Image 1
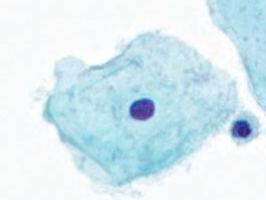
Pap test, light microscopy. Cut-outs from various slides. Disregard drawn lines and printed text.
Read as superficial squamous cell(s).
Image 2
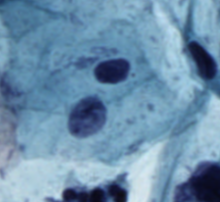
Seen here: intermediate squamous cell(s) (category: normal cellular component).
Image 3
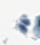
Trichomonas vaginalis. Category: organism.
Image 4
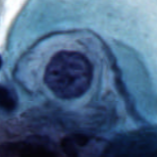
LSIL. Category: epithelial cell abnormality, squamous.
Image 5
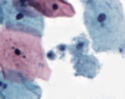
Seen here: Trichomonas vaginalis (category: organism).
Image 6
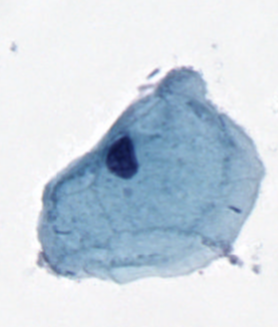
Intermediate squamous cell(s). Category: normal cellular component.
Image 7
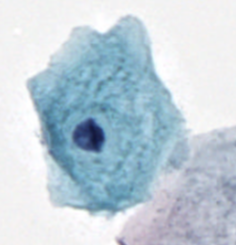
This shows intermediate squamous cell(s).
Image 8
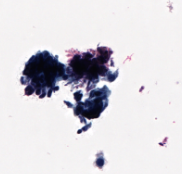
This shows HSIL.